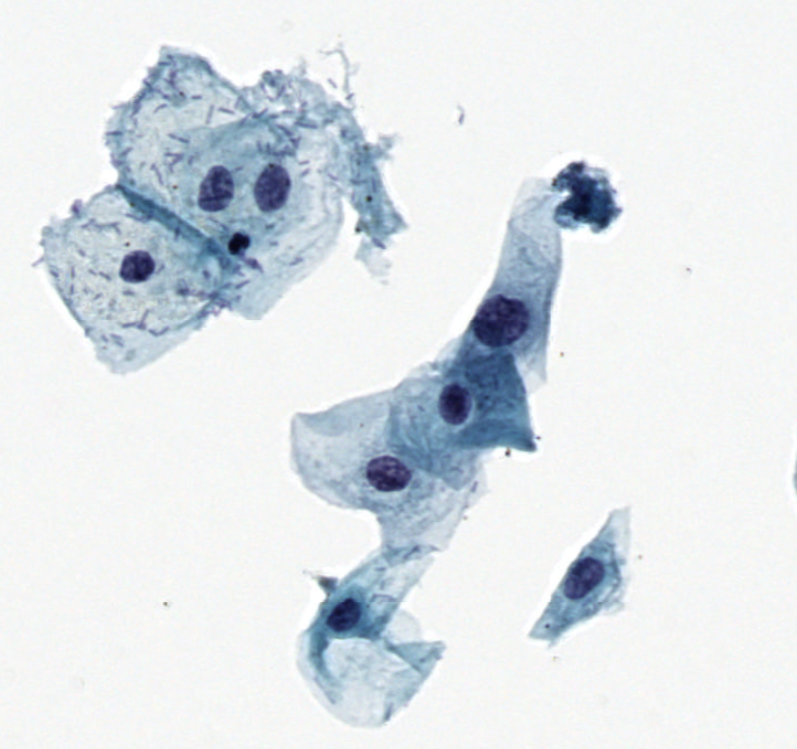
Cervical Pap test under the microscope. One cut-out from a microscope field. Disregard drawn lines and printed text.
This shows intermediate squamous cell(s).